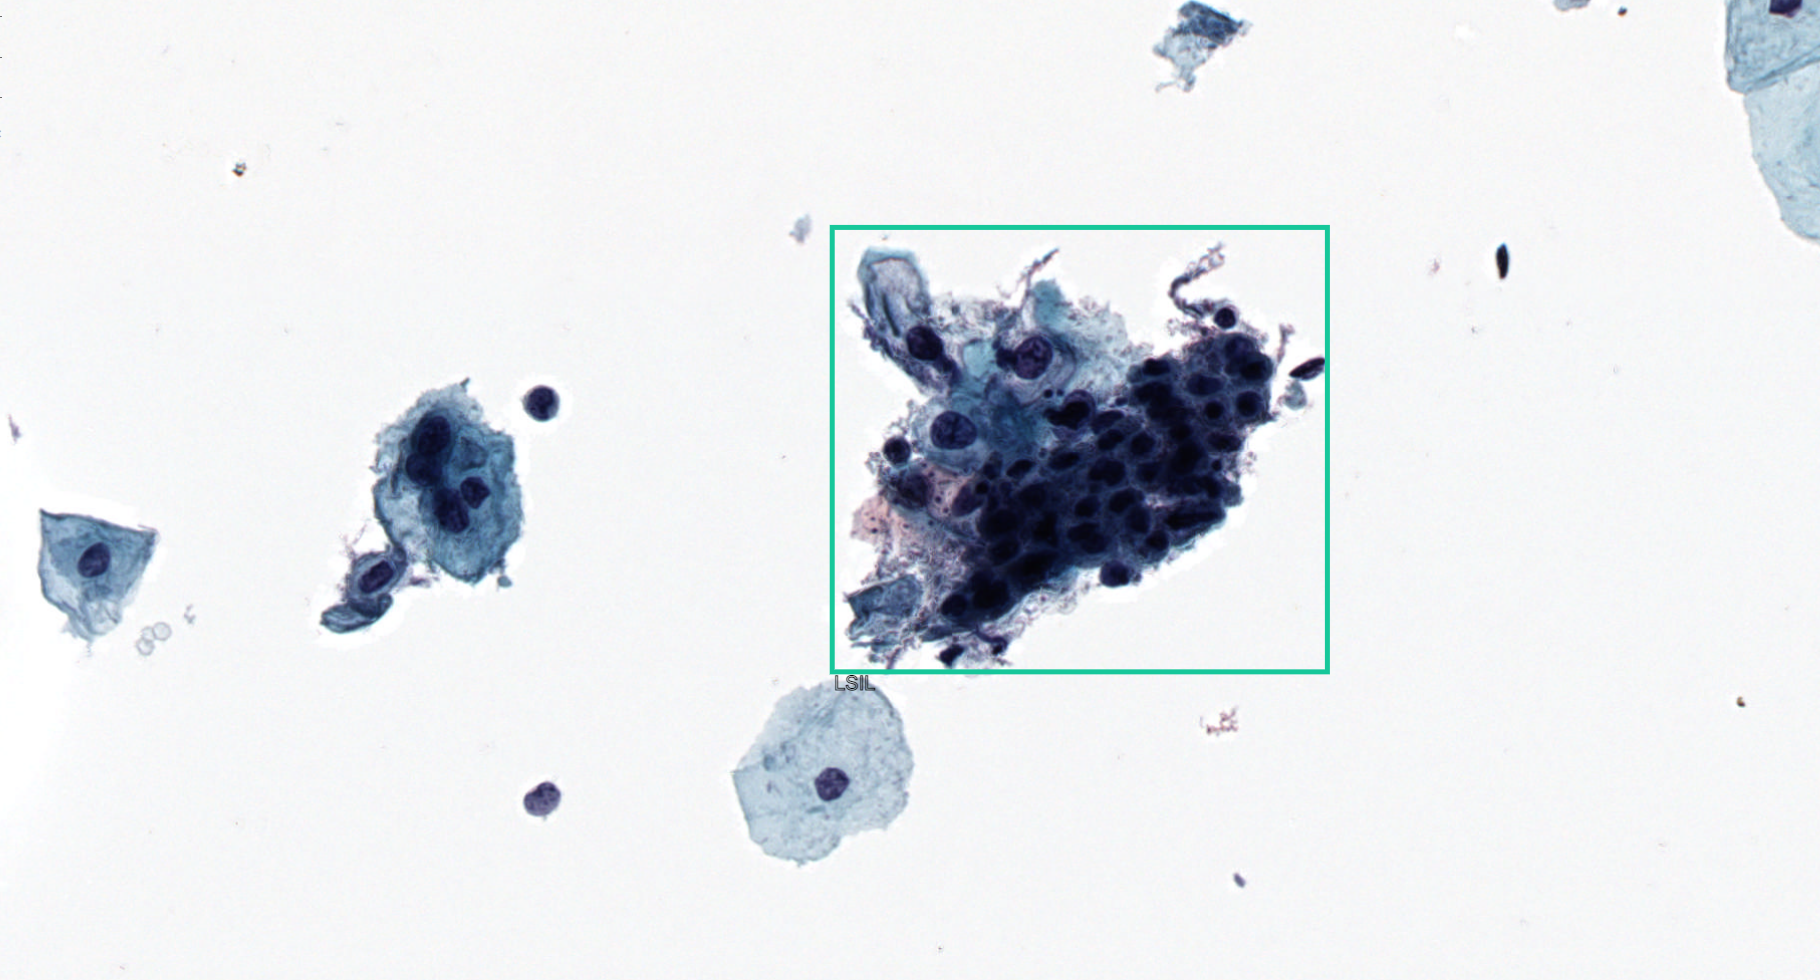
Papanicolaou-stained cervical cytology.
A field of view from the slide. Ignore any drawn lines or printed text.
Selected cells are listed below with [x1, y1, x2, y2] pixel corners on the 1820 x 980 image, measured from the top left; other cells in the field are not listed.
Intermediate squamous cell(s) at [5, 477, 205, 666]
LSIL at [305, 397, 615, 647]
Intermediate squamous cell(s) at [685, 681, 972, 861]
HSIL at [832, 227, 1327, 672]